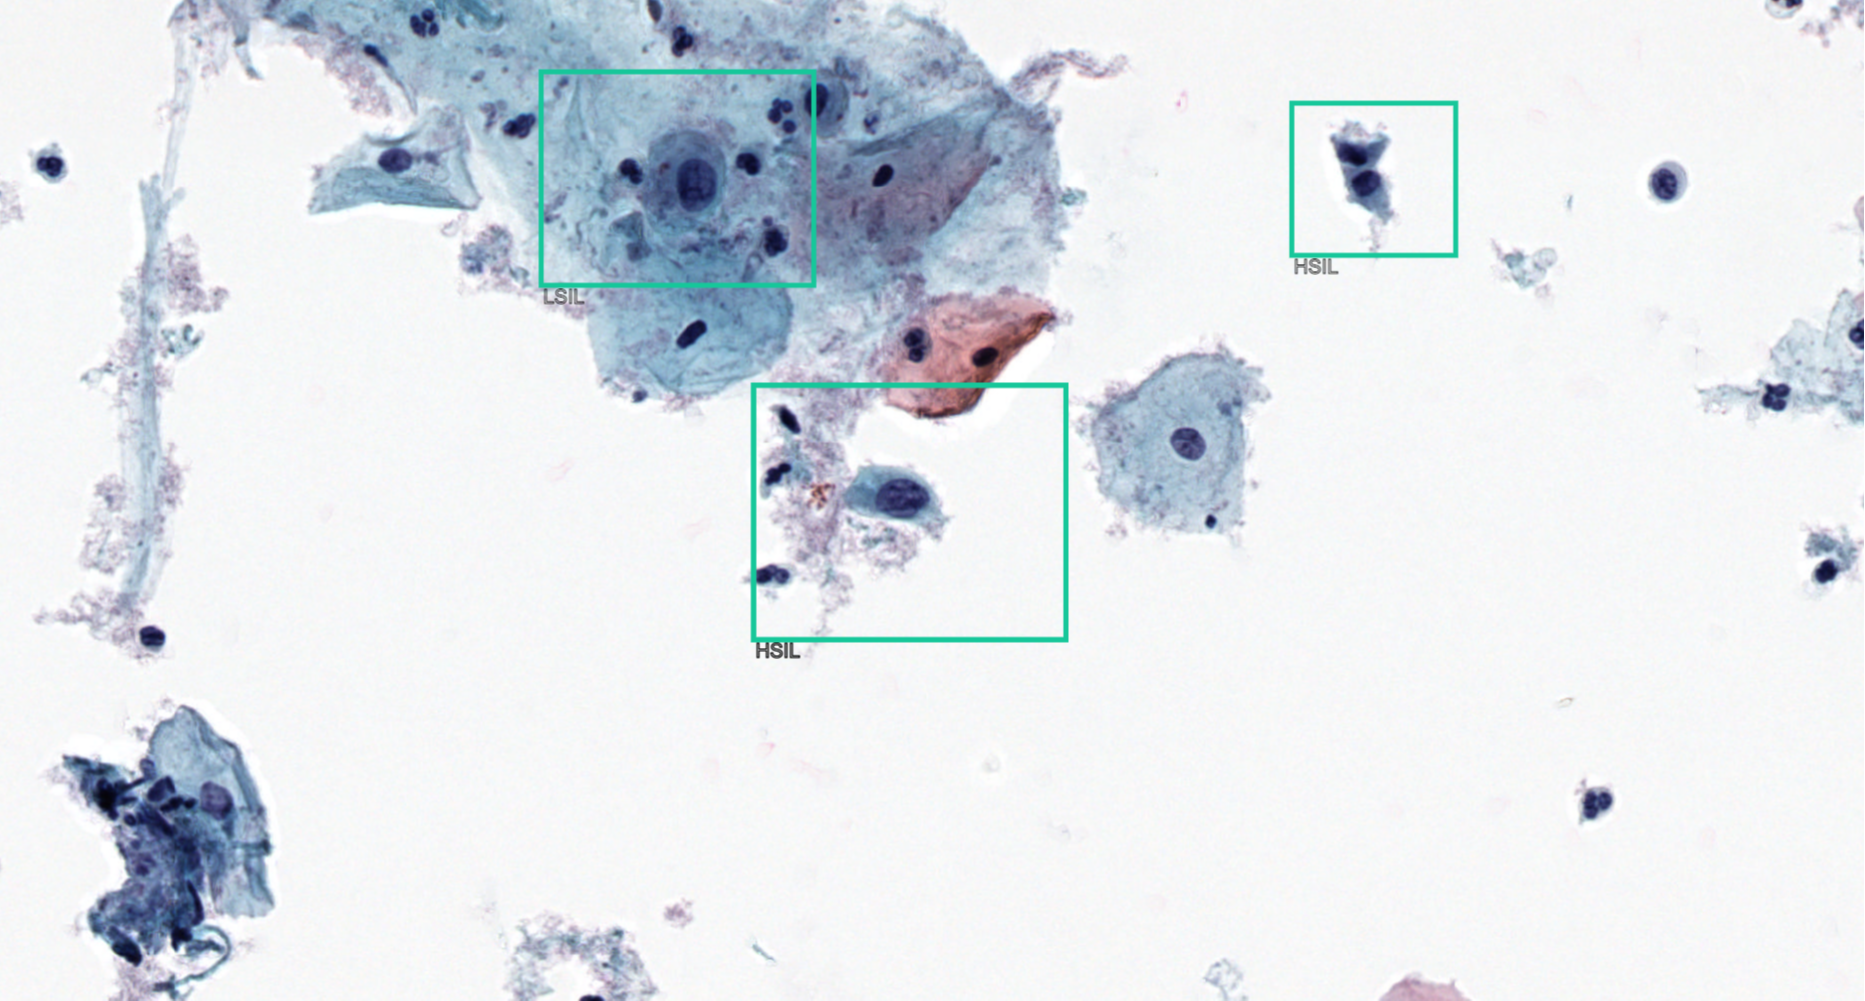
Gynecologic cytology (Pap test).
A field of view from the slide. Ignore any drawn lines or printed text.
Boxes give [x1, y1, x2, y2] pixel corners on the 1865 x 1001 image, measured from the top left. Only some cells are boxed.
ASC-US at [44, 637, 458, 954]
LSIL at [542, 72, 814, 286]
HSIL at [754, 386, 1066, 640]
HSIL at [1292, 104, 1456, 256]